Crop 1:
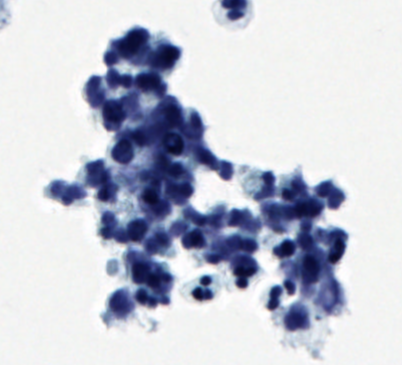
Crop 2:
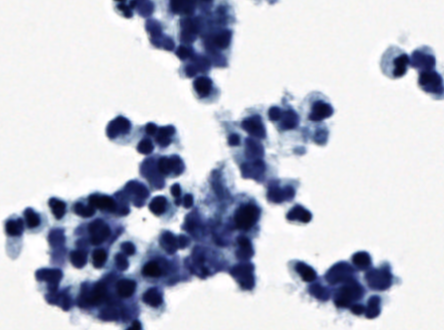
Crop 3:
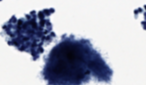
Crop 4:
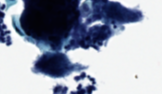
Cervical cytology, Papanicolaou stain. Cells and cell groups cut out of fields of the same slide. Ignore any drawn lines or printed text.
{"crop_1": "neutrophil(s)", "crop_2": "neutrophil(s)", "crop_3": "Actinomyces spp.", "crop_4": "Actinomyces spp."}